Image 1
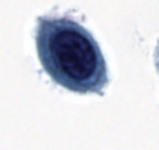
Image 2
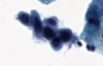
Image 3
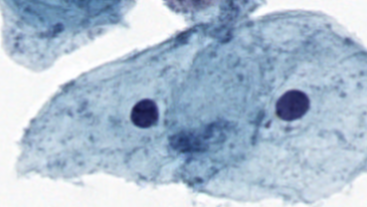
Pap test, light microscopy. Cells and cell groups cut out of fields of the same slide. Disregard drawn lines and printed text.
Image 1: squamous metaplasia
Image 2: squamous metaplasia
Image 3: intermediate squamous cell(s)